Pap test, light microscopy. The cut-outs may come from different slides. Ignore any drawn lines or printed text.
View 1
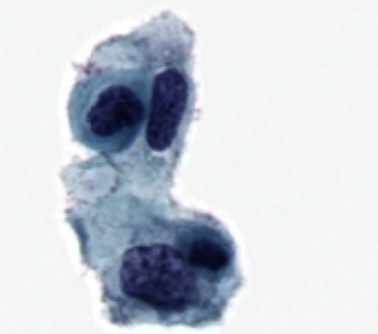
{"finding": "HSIL", "category": "epithelial cell abnormality, squamous"}
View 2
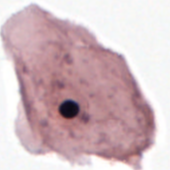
{"finding": "superficial squamous cell(s)", "category": "normal cellular component"}
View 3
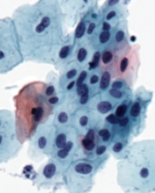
{"finding": "ASC-US", "category": "epithelial cell abnormality, squamous"}
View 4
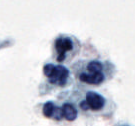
{"finding": "neutrophil(s)"}
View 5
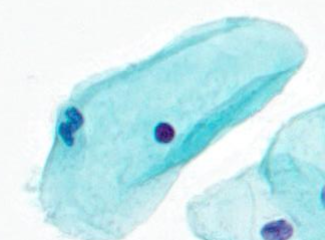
{"finding": "superficial squamous cell(s)", "category": "normal cellular component"}